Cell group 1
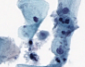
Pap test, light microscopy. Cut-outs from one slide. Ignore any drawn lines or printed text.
Finding: Trichomonas vaginalis
Category: organism
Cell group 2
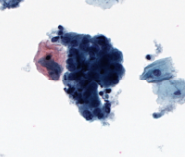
Finding: endocervical cell(s)
Category: normal cellular component